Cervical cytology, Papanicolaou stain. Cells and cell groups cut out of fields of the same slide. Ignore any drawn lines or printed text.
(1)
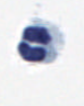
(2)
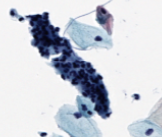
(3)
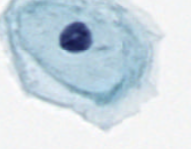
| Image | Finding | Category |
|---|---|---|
| 1 | polymorphonuclear neutrophil(s) | - |
| 2 | polymorphonuclear neutrophil(s) | - |
| 3 | intermediate squamous cell(s) | normal cellular component |